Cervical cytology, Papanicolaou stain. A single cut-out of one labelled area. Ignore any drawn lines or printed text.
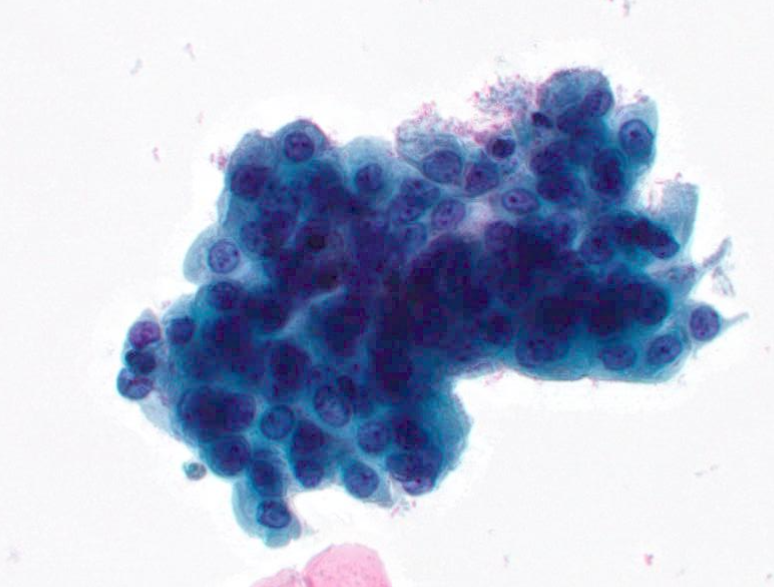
Interpretation: squamous metaplasia.